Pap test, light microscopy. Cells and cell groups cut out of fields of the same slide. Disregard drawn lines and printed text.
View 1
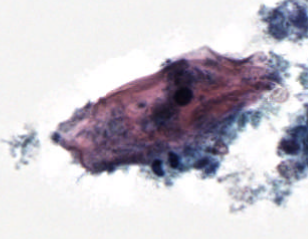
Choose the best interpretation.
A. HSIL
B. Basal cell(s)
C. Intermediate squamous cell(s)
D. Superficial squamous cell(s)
D. Superficial squamous cell(s)
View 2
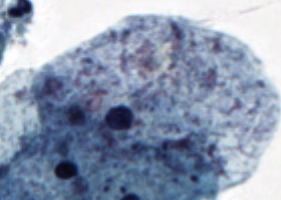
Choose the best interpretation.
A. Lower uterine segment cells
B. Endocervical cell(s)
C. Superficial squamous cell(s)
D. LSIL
C. Superficial squamous cell(s)